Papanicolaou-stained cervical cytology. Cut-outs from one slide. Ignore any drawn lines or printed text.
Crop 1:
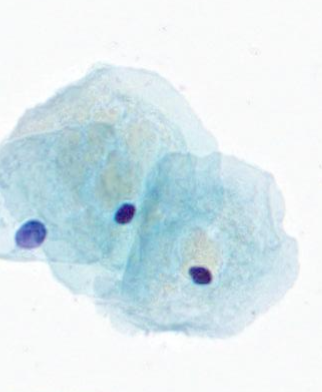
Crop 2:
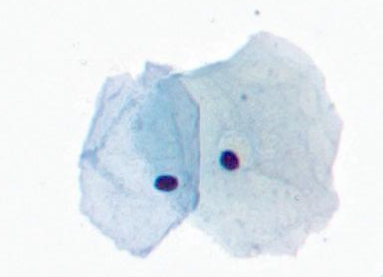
Crop 1: superficial squamous cell(s)
Crop 2: superficial squamous cell(s)